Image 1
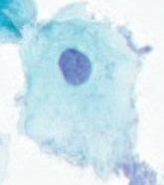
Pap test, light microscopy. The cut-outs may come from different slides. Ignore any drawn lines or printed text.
The finding here is intermediate squamous cell(s).
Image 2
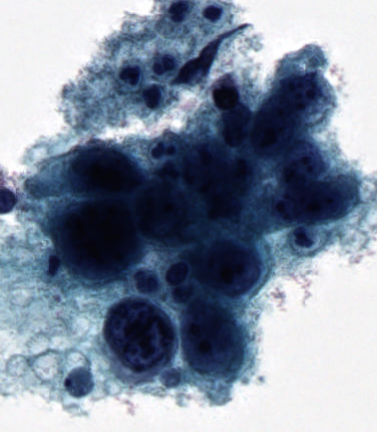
Adenocarcinoma, NOS.
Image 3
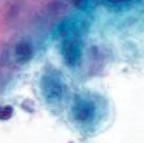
Read as Trichomonas vaginalis.
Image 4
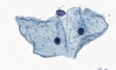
This shows superficial squamous cell(s).
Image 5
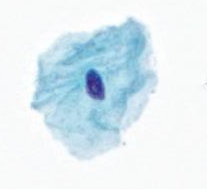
The finding here is intermediate squamous cell(s).